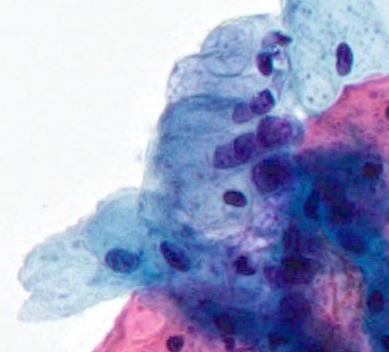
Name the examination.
Gynecologic cytology (Pap test).
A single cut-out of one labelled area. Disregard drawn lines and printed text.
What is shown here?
Read as endocervical glandular cell(s).